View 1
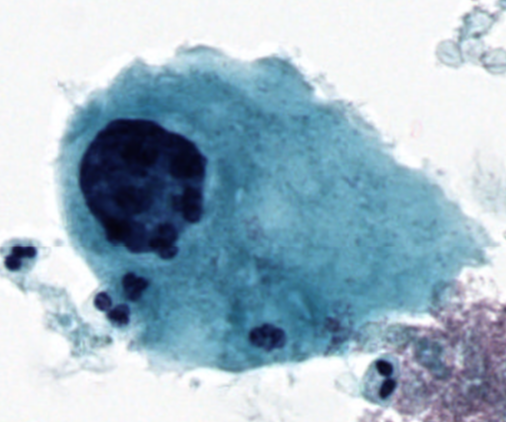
Gynecologic cytology (Pap test).
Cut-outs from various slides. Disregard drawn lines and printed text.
Finding: LSIL
Category: epithelial cell abnormality, squamous
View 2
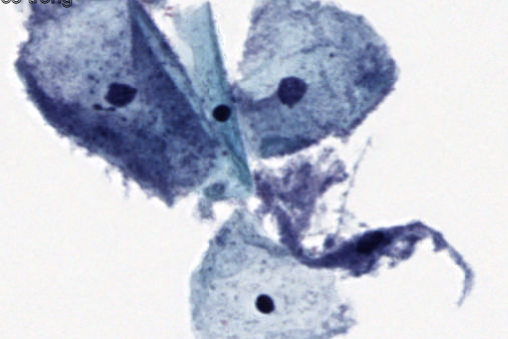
Finding: Gardnerella vaginalis (shift in flora suggestive of bacterial vaginosis)
Category: organism